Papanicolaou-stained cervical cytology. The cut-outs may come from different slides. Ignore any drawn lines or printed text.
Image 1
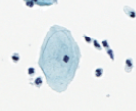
Superficial squamous cell(s).
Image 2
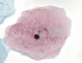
Seen here: superficial squamous cell(s) (category: normal cellular component).
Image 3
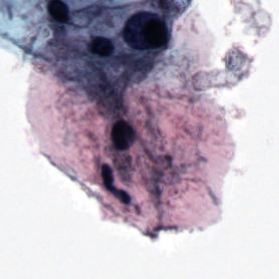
The finding here is superficial squamous cell(s).
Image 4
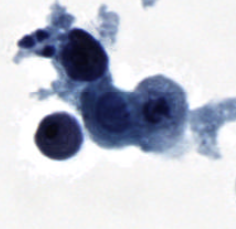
Read as parabasal cell(s).
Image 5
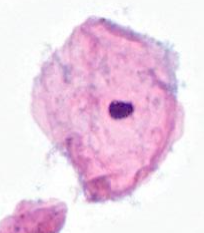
This shows superficial squamous cell(s).